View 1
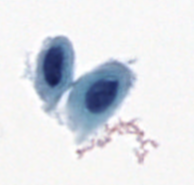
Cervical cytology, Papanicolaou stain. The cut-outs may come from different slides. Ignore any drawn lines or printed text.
Finding: squamous metaplasia
Category: non-neoplastic finding
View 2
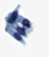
Finding: endocervical cell(s)
Category: normal cellular component
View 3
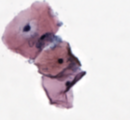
Finding: superficial squamous cell(s)
Category: normal cellular component
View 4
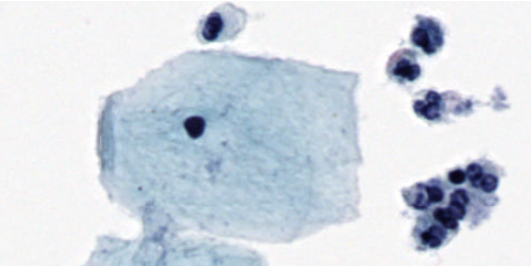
Finding: superficial squamous cell(s)
Category: normal cellular component
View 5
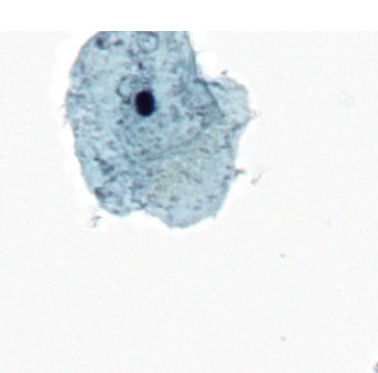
Finding: superficial squamous cell(s)
Category: normal cellular component
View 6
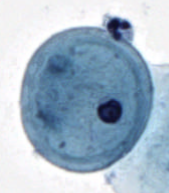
Finding: intermediate squamous cell(s)
Category: normal cellular component
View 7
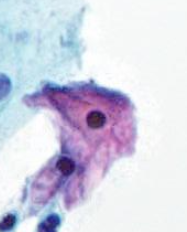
Finding: superficial squamous cell(s)
Category: normal cellular component
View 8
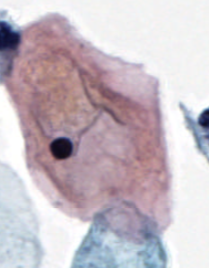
Finding: superficial squamous cell(s)
Category: normal cellular component